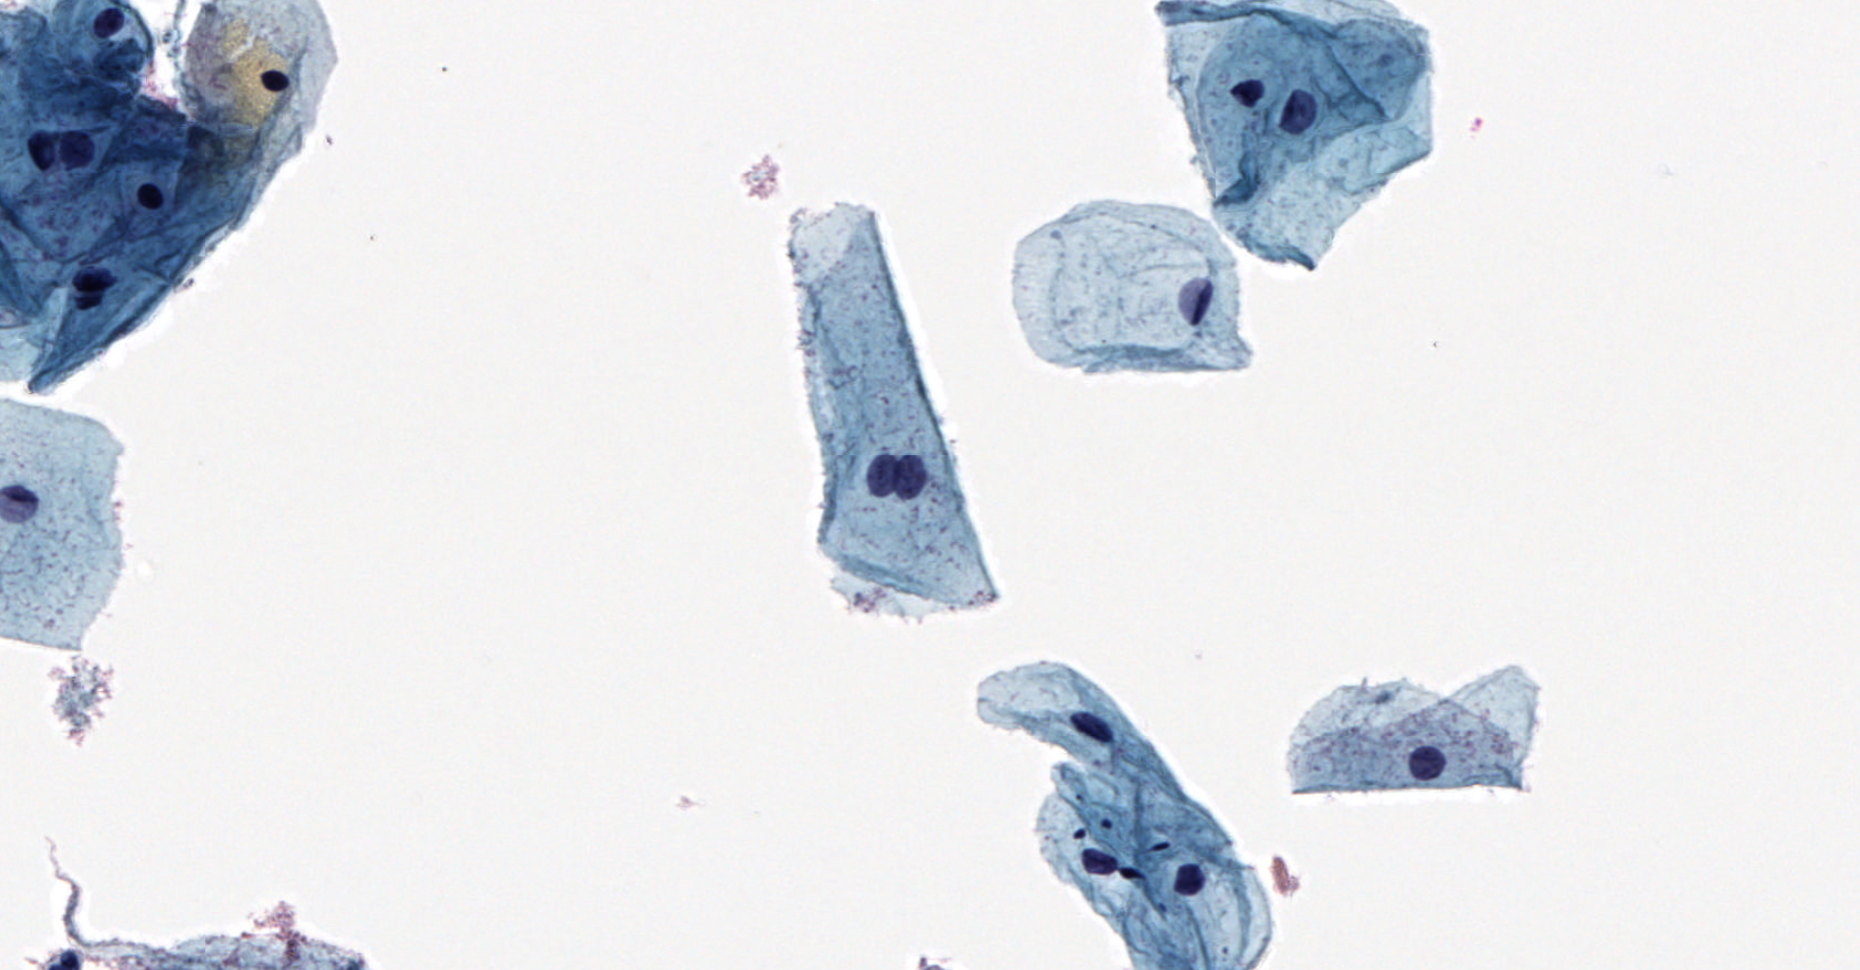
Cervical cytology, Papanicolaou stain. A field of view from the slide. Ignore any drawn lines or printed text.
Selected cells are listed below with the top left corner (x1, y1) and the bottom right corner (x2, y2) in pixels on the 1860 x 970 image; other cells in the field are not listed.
- x1=724, y1=152, x2=1010, y2=648: intermediate squamous cell(s)
- x1=958, y1=654, x2=1252, y2=970: intermediate squamous cell(s)
- x1=1136, y1=0, x2=1466, y2=285: intermediate squamous cell(s)
- x1=1258, y1=641, x2=1573, y2=826: Gardnerella vaginalis